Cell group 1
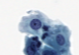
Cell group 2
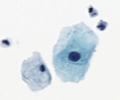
Pap test, light microscopy.
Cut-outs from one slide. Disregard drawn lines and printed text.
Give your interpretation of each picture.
Cell group 1: endocervical cell(s)
Cell group 2: intermediate squamous cell(s)